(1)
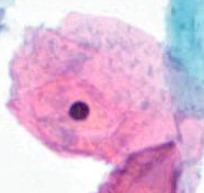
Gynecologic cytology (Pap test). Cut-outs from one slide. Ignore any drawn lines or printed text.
Interpretation: superficial squamous cell(s).
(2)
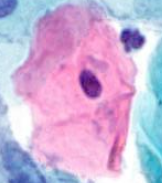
Superficial squamous cell(s). Category: normal cellular component.
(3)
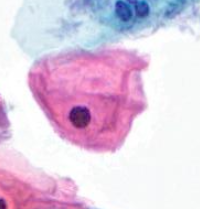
Read as superficial squamous cell(s).
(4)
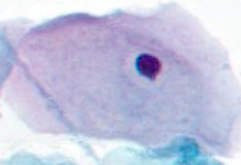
Superficial squamous cell(s).
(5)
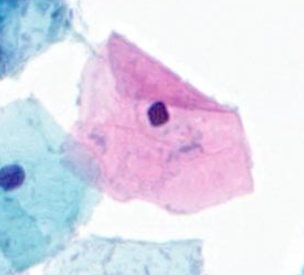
The finding here is superficial squamous cell(s).